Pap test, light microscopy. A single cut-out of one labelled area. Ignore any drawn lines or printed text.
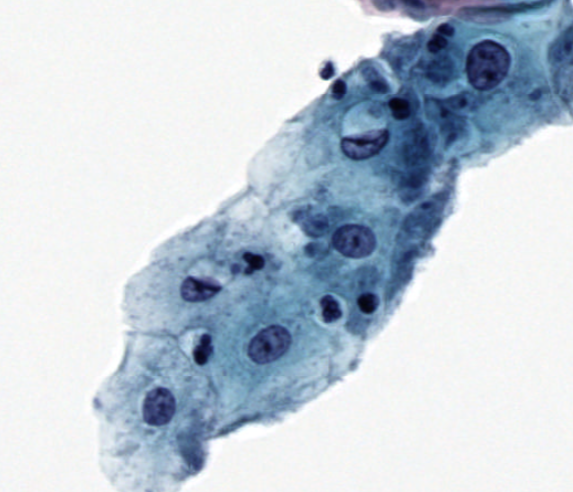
Finding: intermediate squamous cell(s)
Category: normal cellular component